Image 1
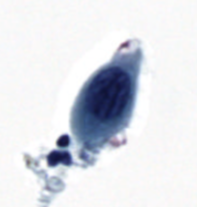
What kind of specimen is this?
Pap test, light microscopy.
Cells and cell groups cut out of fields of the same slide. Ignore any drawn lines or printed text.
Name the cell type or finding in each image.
Read as atypical squamous cells, cannot exclude HSIL (ASC-H).
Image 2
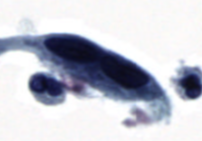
Seen here: HSIL (category: epithelial cell abnormality, squamous).
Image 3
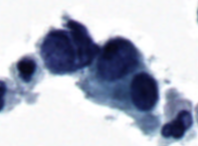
HSIL.
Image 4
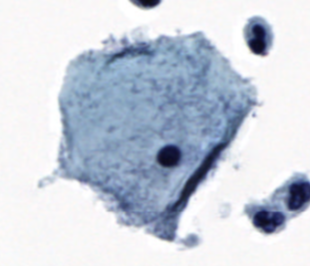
Superficial squamous cell(s).
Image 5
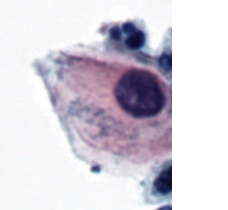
Interpretation: ASC-US.